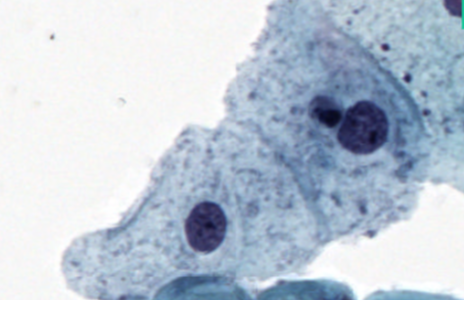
Pap test, light microscopy.
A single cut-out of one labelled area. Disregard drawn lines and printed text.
Atypical squamous cells of undetermined significance (ASC-US). Category: epithelial cell abnormality, squamous.